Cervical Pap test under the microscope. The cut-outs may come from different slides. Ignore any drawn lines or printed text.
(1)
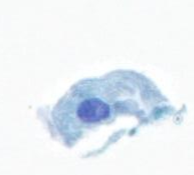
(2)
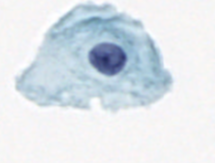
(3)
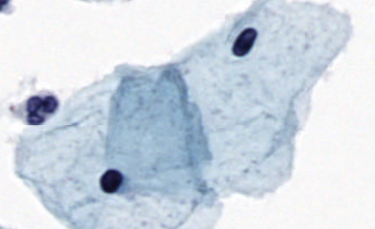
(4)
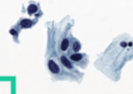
{"image_1": "intermediate squamous cell(s)", "image_2": "intermediate squamous cell(s)", "image_3": "superficial squamous cell(s)", "image_4": "ASC-H"}